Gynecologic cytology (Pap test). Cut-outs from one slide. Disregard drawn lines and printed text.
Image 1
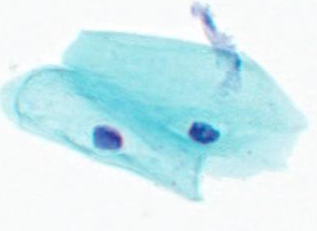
Intermediate squamous cell(s). Category: normal cellular component.
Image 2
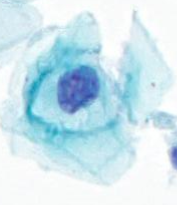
LSIL.
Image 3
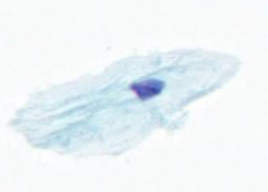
Intermediate squamous cell(s).
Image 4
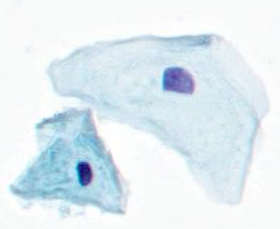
Seen here: intermediate squamous cell(s) (category: normal cellular component).
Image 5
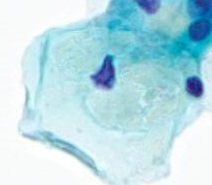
Interpretation: intermediate squamous cell(s).